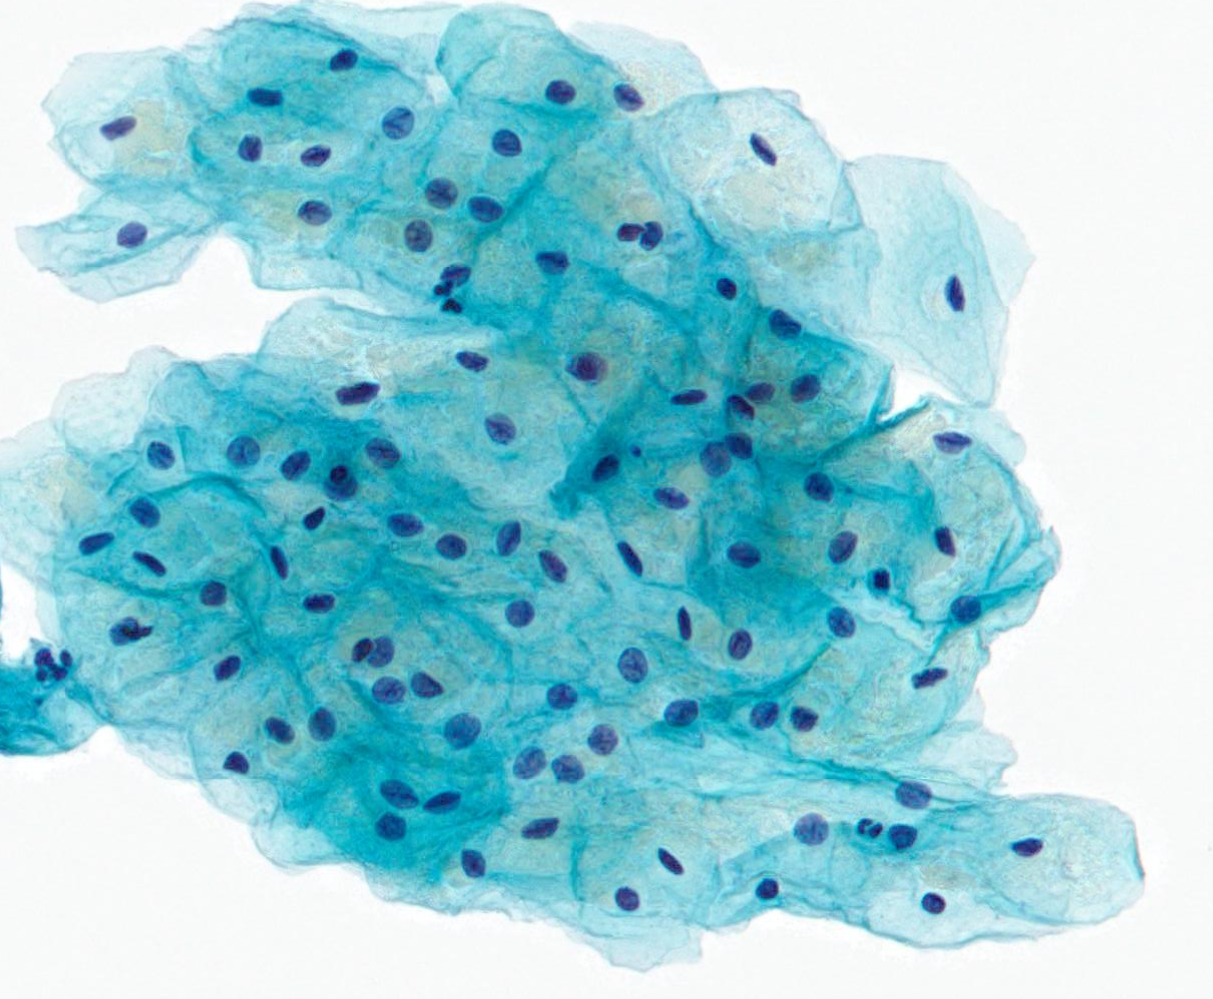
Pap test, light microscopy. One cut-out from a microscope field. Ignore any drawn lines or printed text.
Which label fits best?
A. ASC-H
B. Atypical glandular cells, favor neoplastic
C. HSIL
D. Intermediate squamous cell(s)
D. Intermediate squamous cell(s)